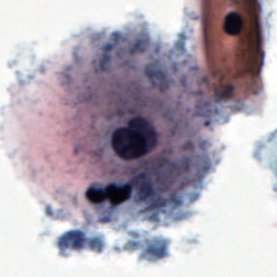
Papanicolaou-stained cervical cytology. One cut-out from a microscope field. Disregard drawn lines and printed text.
Shift in flora suggestive of bacterial vaginosis.